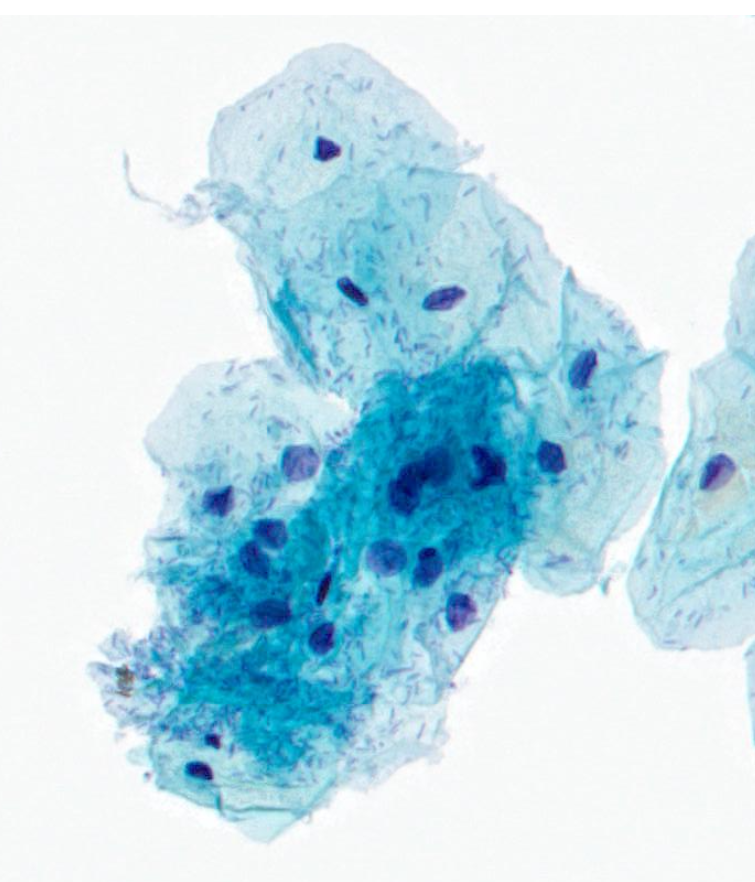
Papanicolaou-stained cervical cytology.
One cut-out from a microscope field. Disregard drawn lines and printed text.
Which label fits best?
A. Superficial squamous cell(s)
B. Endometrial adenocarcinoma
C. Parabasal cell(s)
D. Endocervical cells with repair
A. Superficial squamous cell(s)